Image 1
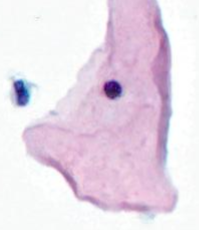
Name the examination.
Gynecologic cytology (Pap test).
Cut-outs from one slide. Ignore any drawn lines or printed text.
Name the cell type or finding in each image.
Read as superficial squamous cell(s).
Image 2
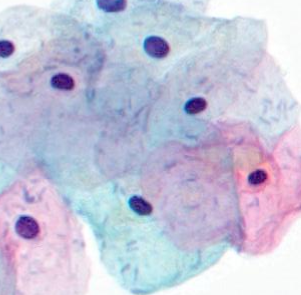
Seen here: superficial squamous cell(s) (category: normal cellular component).